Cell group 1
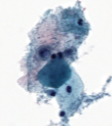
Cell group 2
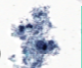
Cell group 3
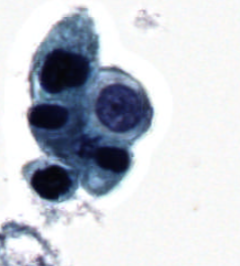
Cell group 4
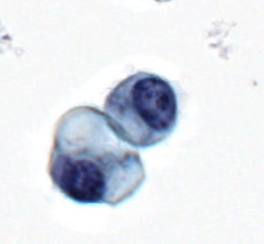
Pap test, light microscopy.
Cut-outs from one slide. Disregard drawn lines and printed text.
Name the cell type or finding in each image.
Cell group 1: shift in flora suggestive of bacterial vaginosis
Cell group 2: shift in flora suggestive of bacterial vaginosis
Cell group 3: atypical endocervical cells, favor neoplastic
Cell group 4: endometrial cells